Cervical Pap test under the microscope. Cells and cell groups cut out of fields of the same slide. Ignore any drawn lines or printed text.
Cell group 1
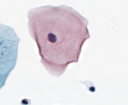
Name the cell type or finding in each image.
Seen here: superficial squamous cell(s) (category: normal cellular component).
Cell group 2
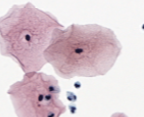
Read as superficial squamous cell(s).
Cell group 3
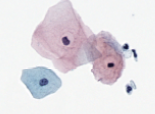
Superficial squamous cell(s).
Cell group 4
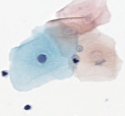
Seen here: superficial squamous cell(s) (category: normal cellular component).